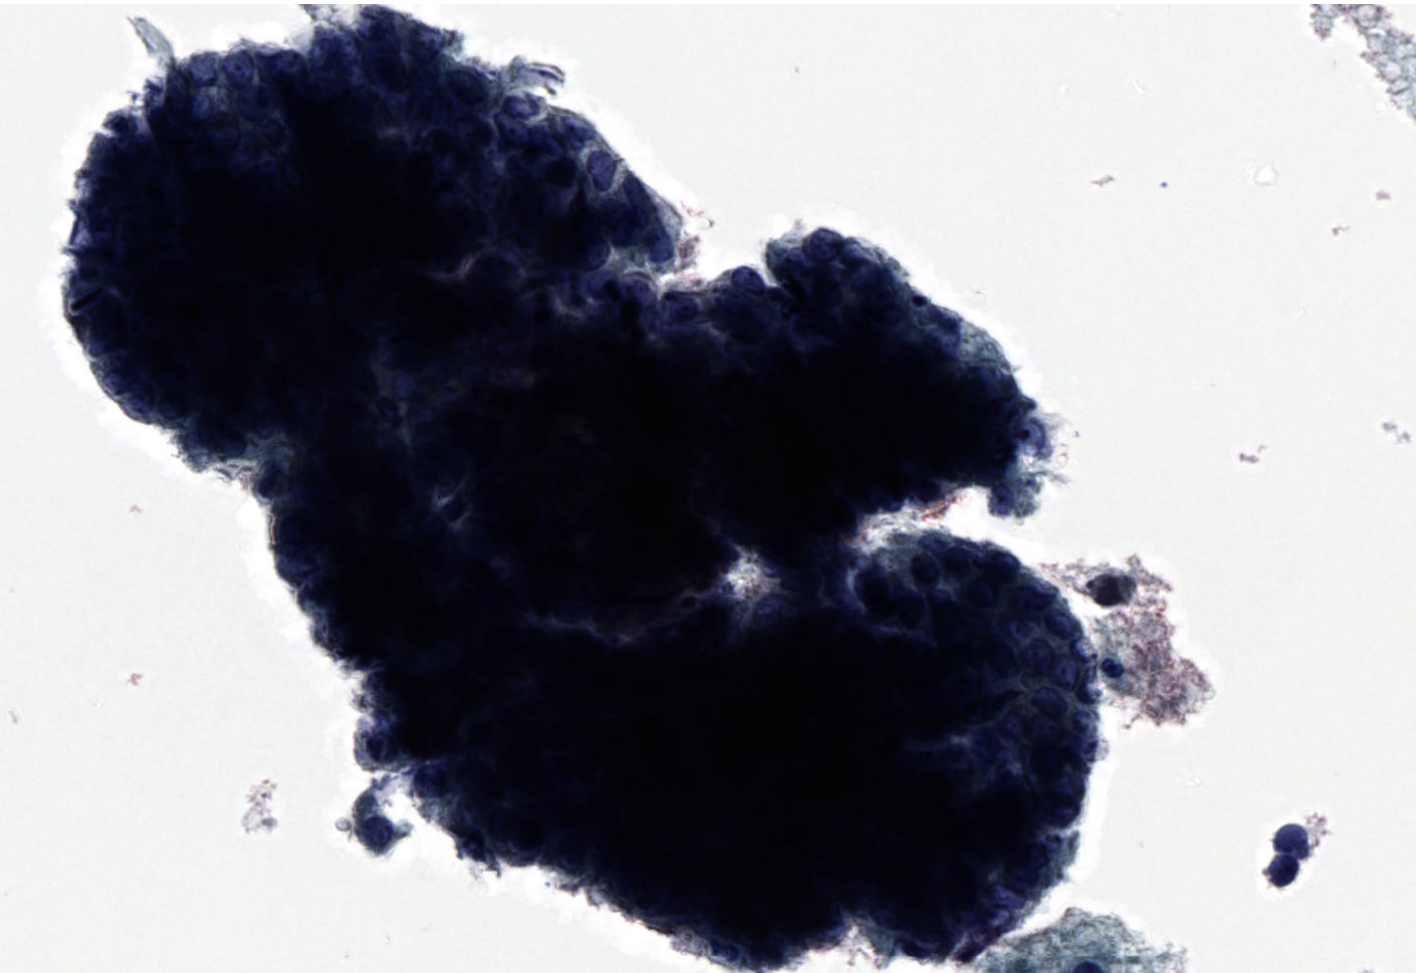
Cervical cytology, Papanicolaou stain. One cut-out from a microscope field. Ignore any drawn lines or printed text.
Finding: HSIL
Category: epithelial cell abnormality, squamous